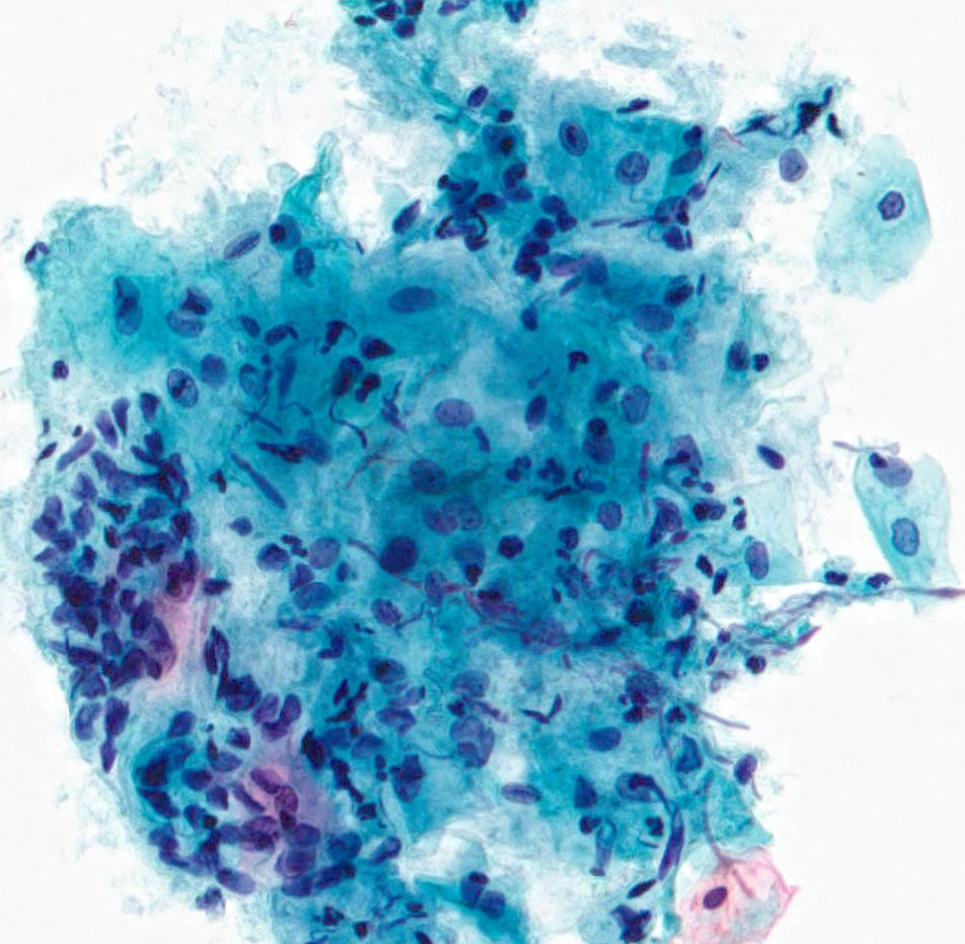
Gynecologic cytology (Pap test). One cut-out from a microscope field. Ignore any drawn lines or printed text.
{"finding": "Candida spp.", "category": "organism"}